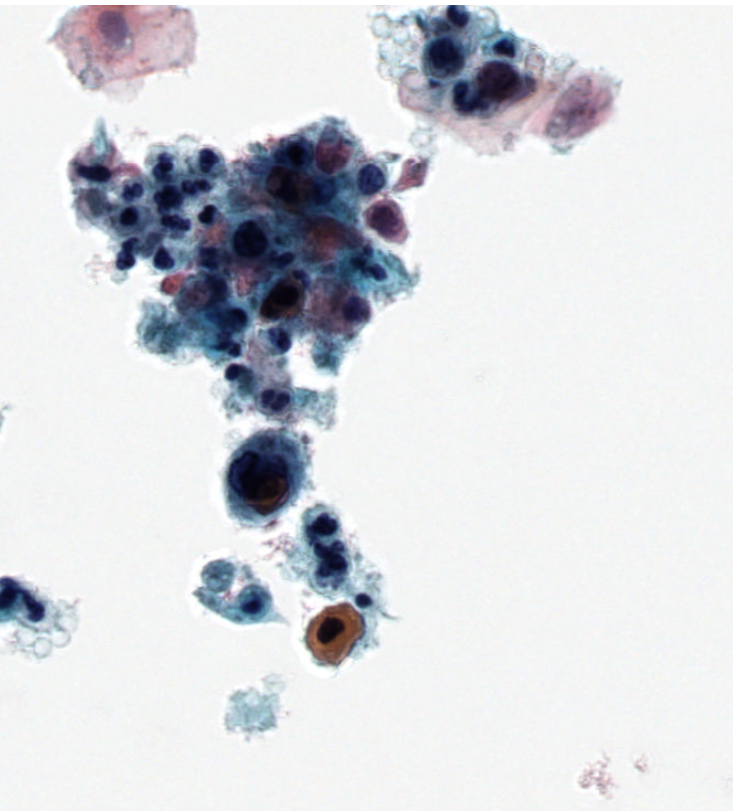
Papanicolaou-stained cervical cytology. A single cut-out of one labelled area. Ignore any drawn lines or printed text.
The finding here is high-grade squamous intraepithelial lesion (HSIL).